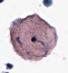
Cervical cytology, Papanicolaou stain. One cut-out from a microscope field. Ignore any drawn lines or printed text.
Read as superficial squamous cell(s).